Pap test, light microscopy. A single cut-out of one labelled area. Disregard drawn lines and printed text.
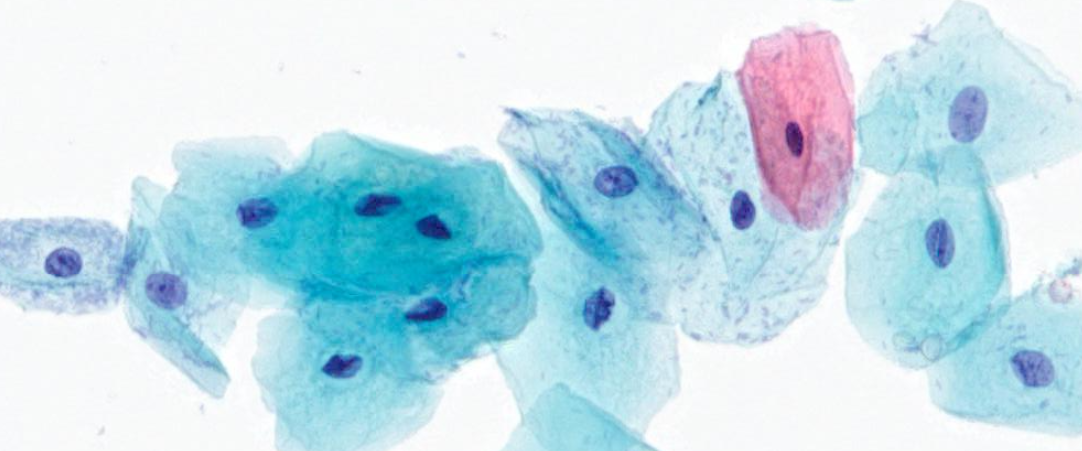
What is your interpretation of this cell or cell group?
This shows intermediate squamous cell(s).